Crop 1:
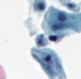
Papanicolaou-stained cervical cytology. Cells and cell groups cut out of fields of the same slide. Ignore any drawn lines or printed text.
Seen here: Trichomonas vaginalis (category: organism).
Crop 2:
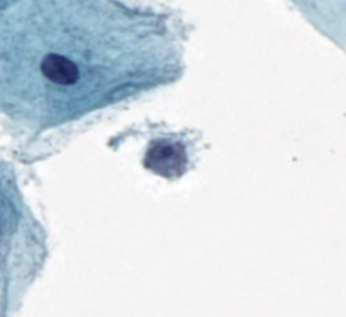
This shows Trichomonas vaginalis.
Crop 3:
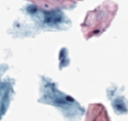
Trichomonas vaginalis.
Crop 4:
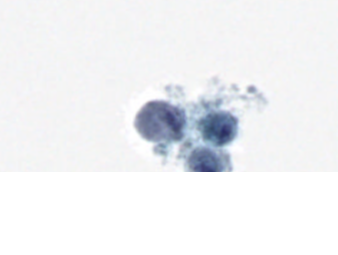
Trichomonas vaginalis.
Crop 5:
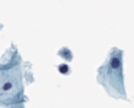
This shows Trichomonas vaginalis.
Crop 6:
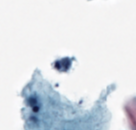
Read as Trichomonas vaginalis.
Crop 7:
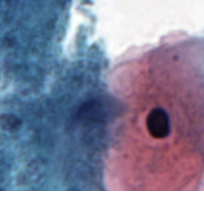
Trichomonas vaginalis. Category: organism.
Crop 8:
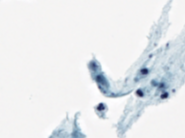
Seen here: Trichomonas vaginalis (category: organism).